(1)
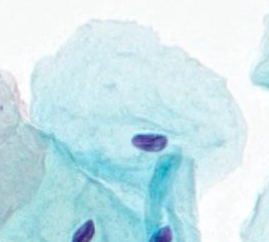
Pap test, light microscopy.
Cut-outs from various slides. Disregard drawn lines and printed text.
Intermediate squamous cell(s). Category: normal cellular component.
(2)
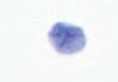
This shows lymphocyte(s).
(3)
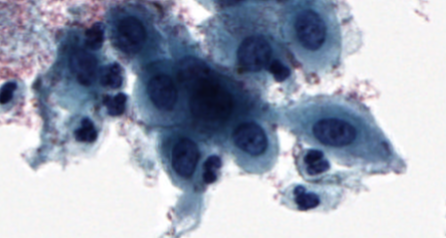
Read as parabasal cell(s).
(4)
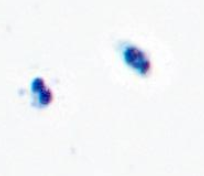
The finding here is polymorphonuclear neutrophil(s).
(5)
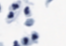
Interpretation: Trichomonas vaginalis.